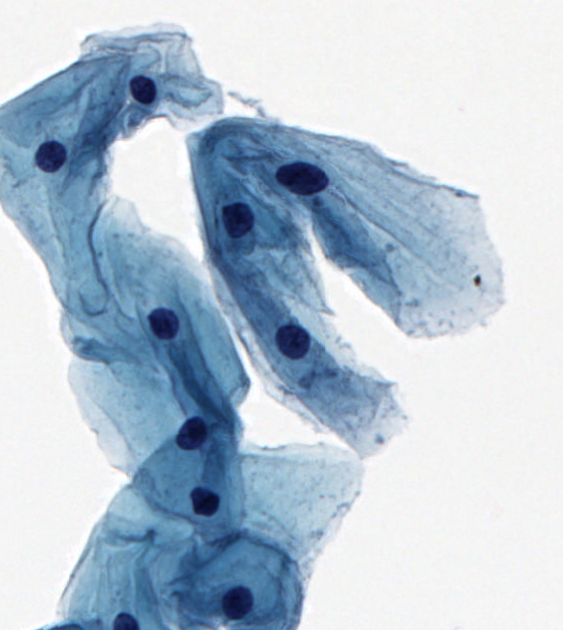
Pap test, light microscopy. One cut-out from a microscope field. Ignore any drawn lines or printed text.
Read as intermediate squamous cell(s).